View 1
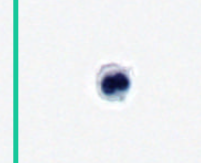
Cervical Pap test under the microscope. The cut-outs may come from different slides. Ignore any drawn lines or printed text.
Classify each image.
Interpretation: neutrophil(s).
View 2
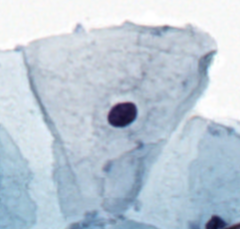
Intermediate squamous cell(s).
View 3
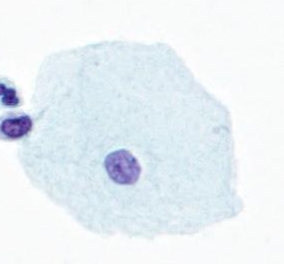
Seen here: intermediate squamous cell(s) (category: normal cellular component).
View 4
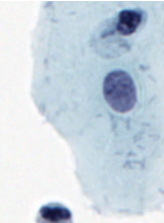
Interpretation: intermediate squamous cell(s).
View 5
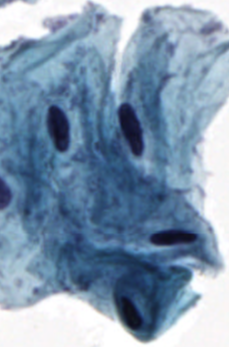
Read as superficial squamous cell(s).